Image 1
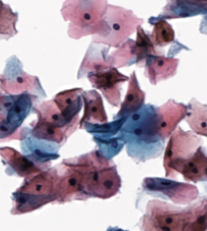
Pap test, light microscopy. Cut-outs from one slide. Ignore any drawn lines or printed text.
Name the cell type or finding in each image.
Superficial squamous cell(s). Category: normal cellular component.
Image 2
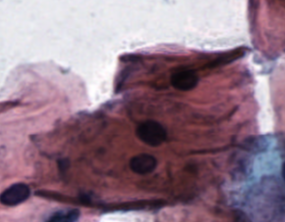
Seen here: superficial squamous cell(s) (category: normal cellular component).
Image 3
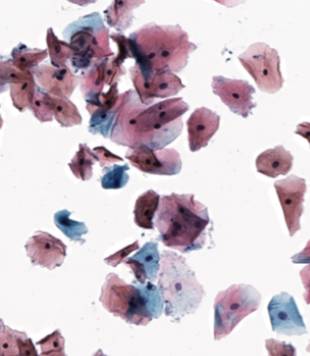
Candida spp. Category: organism.